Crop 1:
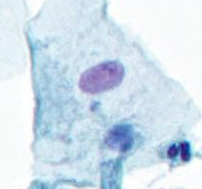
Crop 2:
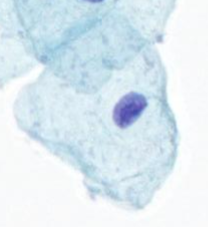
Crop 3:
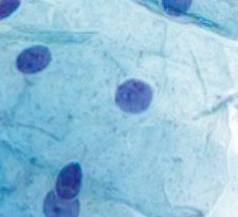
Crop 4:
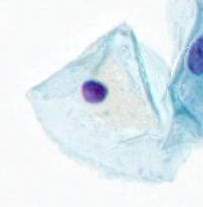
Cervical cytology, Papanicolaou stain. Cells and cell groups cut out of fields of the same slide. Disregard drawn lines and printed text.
Crop 1: intermediate squamous cell(s)
Crop 2: intermediate squamous cell(s)
Crop 3: intermediate squamous cell(s)
Crop 4: superficial squamous cell(s)